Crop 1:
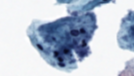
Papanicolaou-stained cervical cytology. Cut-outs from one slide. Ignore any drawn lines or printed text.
Finding: Gardnerella vaginalis (shift in flora suggestive of bacterial vaginosis)
Category: organism
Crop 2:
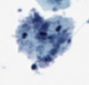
Finding: Gardnerella vaginalis (shift in flora suggestive of bacterial vaginosis)
Category: organism
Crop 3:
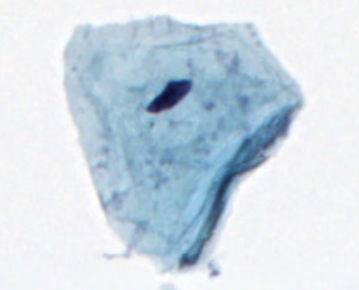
Finding: superficial squamous cell(s)
Category: normal cellular component
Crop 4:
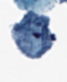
Finding: Gardnerella vaginalis (shift in flora suggestive of bacterial vaginosis)
Category: organism
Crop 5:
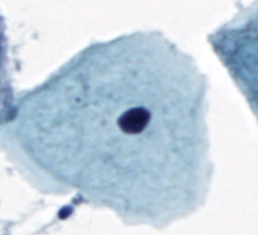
Finding: intermediate squamous cell(s)
Category: normal cellular component
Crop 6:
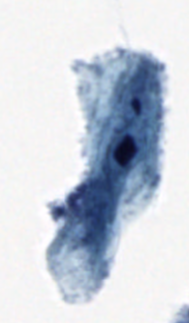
Finding: superficial squamous cell(s)
Category: normal cellular component